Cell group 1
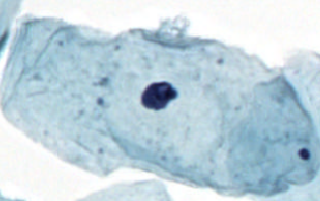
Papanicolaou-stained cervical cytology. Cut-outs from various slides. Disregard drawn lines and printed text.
Read as intermediate squamous cell(s).
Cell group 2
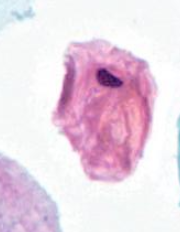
The finding here is superficial squamous cell(s).